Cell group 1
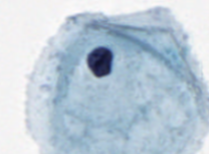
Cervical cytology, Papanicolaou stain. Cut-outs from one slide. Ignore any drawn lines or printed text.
Finding: superficial squamous cell(s)
Category: normal cellular component
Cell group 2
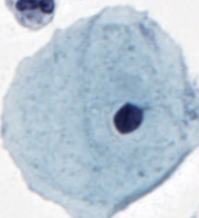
Finding: superficial squamous cell(s)
Category: normal cellular component
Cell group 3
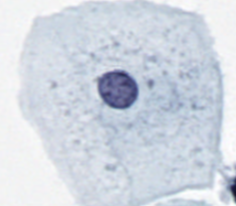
Finding: intermediate squamous cell(s)
Category: normal cellular component
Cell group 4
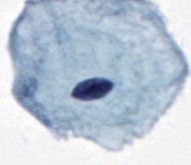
Finding: superficial squamous cell(s)
Category: normal cellular component
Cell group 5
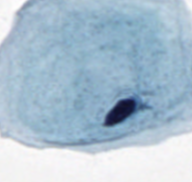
Finding: superficial squamous cell(s)
Category: normal cellular component
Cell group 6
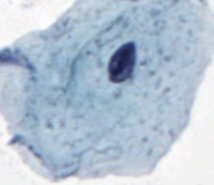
Finding: intermediate squamous cell(s)
Category: normal cellular component
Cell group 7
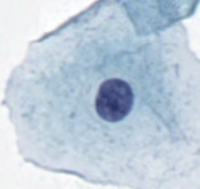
Finding: intermediate squamous cell(s)
Category: normal cellular component
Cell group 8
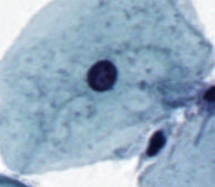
Finding: superficial squamous cell(s)
Category: normal cellular component